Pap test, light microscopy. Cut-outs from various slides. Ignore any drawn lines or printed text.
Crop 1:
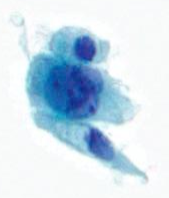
Finding: atypical glandular cells, not otherwise specified (AGC-NOS)
Category: epithelial cell abnormality, glandular
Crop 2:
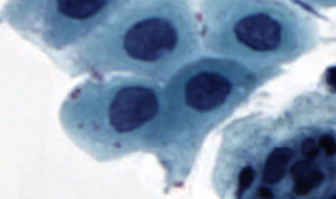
Finding: squamous metaplasia
Category: non-neoplastic finding